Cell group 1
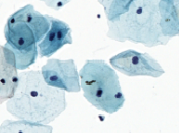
Cervical Pap test under the microscope.
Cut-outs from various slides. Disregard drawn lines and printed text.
Finding: intermediate squamous cell(s)
Category: normal cellular component
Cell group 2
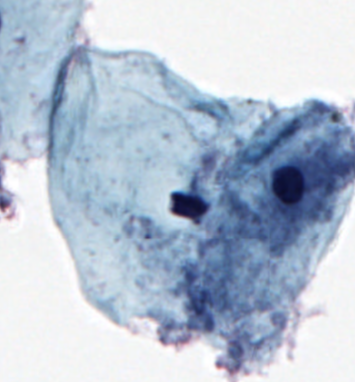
Finding: superficial squamous cell(s)
Category: normal cellular component
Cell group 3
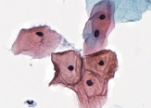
Finding: superficial squamous cell(s)
Category: normal cellular component